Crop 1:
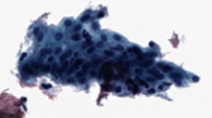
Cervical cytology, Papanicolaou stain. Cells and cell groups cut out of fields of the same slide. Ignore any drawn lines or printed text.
Squamous metaplasia. Category: non-neoplastic finding.
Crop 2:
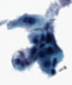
This shows squamous metaplasia.
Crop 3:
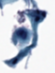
This shows squamous metaplasia.
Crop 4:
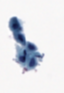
Interpretation: squamous metaplasia.
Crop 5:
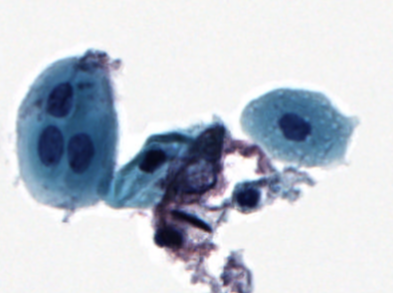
Read as squamous metaplasia.